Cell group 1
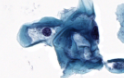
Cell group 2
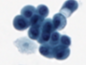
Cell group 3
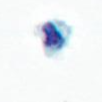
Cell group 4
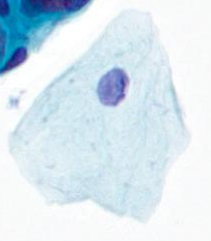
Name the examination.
Pap test, light microscopy.
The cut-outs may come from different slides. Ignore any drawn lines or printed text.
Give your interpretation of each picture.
Cell group 1: LSIL
Cell group 2: parabasal cell(s)
Cell group 3: neutrophil(s)
Cell group 4: ASC-US